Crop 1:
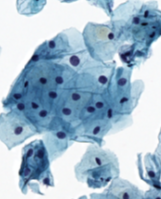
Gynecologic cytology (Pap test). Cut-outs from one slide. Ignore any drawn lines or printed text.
{"finding": "intermediate squamous cell(s)", "category": "normal cellular component"}
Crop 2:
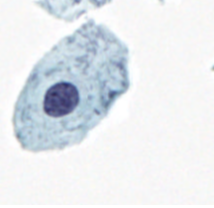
{"finding": "parabasal cell(s)", "category": "normal cellular component"}
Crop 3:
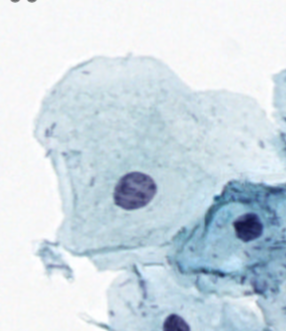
{"finding": "intermediate squamous cell(s)", "category": "normal cellular component"}
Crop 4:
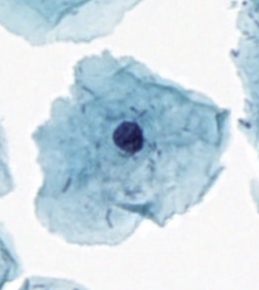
{"finding": "intermediate squamous cell(s)", "category": "normal cellular component"}
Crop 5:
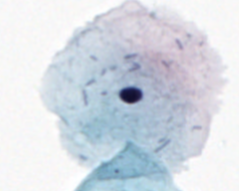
{"finding": "superficial squamous cell(s)", "category": "normal cellular component"}